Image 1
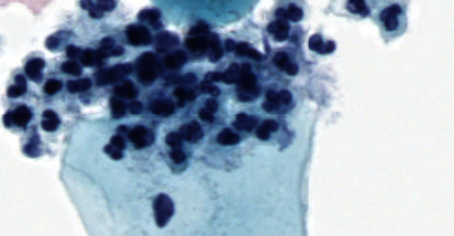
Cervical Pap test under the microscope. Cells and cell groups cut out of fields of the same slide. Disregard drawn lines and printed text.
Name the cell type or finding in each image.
Interpretation: polymorphonuclear neutrophil(s).
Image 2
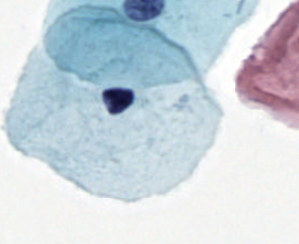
Interpretation: superficial squamous cell(s).
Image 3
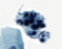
The finding here is polymorphonuclear neutrophil(s).
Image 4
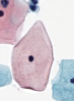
Superficial squamous cell(s).